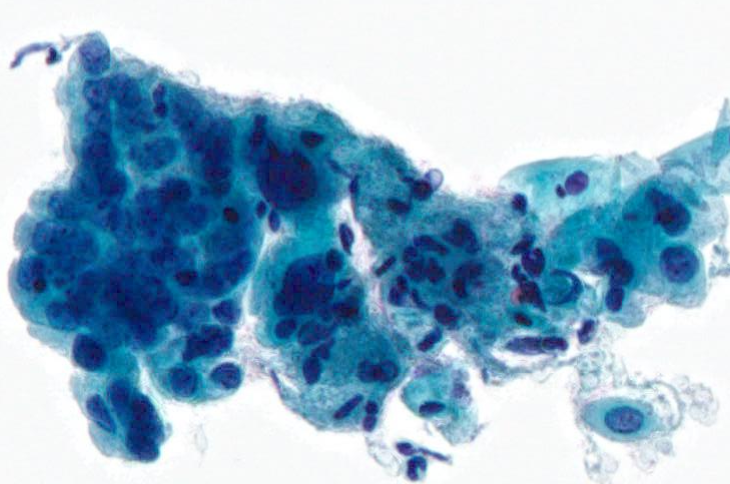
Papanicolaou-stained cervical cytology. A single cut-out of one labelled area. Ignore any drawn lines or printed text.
ASC-H.